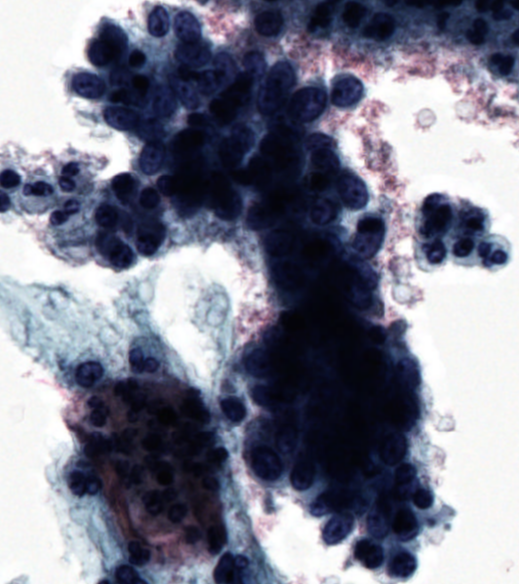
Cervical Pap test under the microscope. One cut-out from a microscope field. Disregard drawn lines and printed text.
The finding here is atypical endometrial cells, not otherwise specified.